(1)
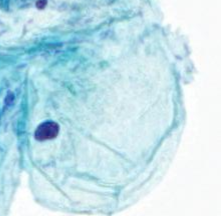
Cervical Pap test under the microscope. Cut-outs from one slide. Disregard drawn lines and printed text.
{"finding": "superficial squamous cell(s)", "category": "normal cellular component"}
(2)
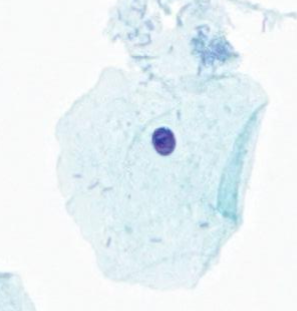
{"finding": "superficial squamous cell(s)", "category": "normal cellular component"}
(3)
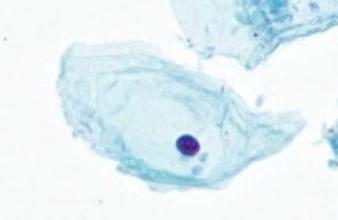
{"finding": "superficial squamous cell(s)", "category": "normal cellular component"}
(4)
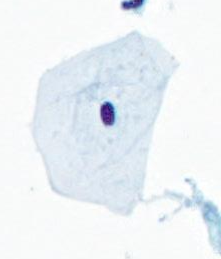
{"finding": "superficial squamous cell(s)", "category": "normal cellular component"}
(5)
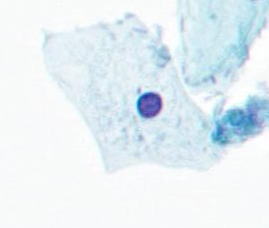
{"finding": "superficial squamous cell(s)", "category": "normal cellular component"}